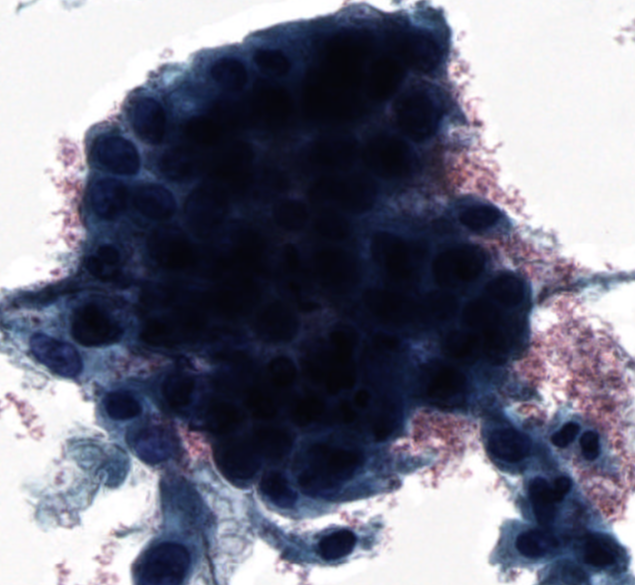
Papanicolaou-stained cervical cytology.
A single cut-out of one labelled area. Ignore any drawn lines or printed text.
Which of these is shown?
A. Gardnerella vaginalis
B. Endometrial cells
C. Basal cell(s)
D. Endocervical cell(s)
D. Endocervical cell(s)